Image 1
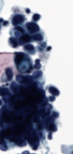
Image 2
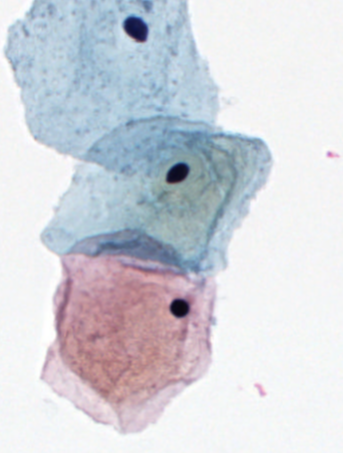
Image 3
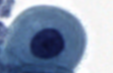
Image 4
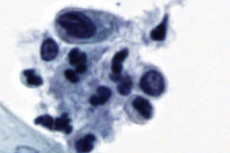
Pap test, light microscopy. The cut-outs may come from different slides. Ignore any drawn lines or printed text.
Image 1: HSIL
Image 2: superficial squamous cell(s)
Image 3: parabasal cell(s)
Image 4: polymorphonuclear neutrophil(s)